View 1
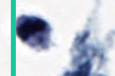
Gynecologic cytology (Pap test).
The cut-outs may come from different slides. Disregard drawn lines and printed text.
This shows neutrophil(s).
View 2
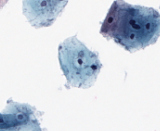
Squamous cell(s) with a perinuclear halo.
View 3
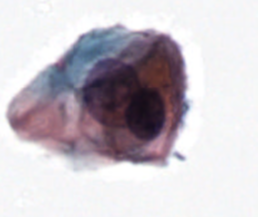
This shows ASC-US.
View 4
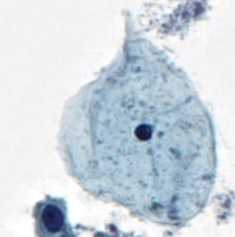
This shows superficial squamous cell(s).
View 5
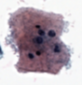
Superficial squamous cell(s). Category: normal cellular component.
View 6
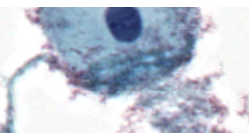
Intermediate squamous cell(s). Category: normal cellular component.
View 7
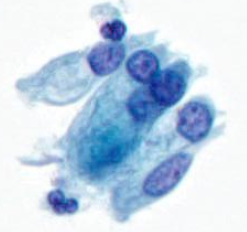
This shows endocervical cell(s).
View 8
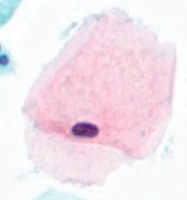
Read as superficial squamous cell(s).